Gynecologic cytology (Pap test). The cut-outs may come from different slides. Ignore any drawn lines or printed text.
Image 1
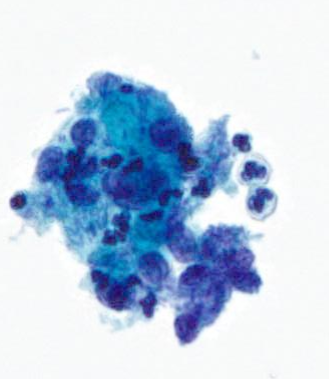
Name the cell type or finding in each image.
This shows low-grade squamous intraepithelial lesion (LSIL).
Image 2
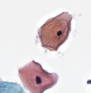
Interpretation: superficial squamous cell(s).
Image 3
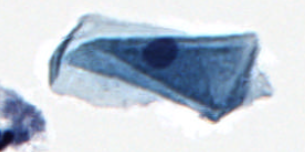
The finding here is intermediate squamous cell(s).
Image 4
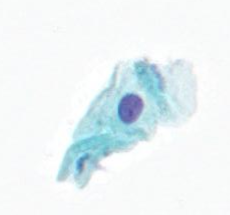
This shows intermediate squamous cell(s).